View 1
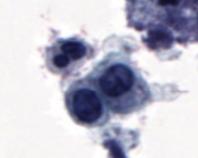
Gynecologic cytology (Pap test).
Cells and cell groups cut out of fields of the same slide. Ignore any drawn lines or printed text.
The finding here is HSV-infected cell(s).
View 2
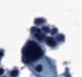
Seen here: HSV-infected cell(s) (category: organism).
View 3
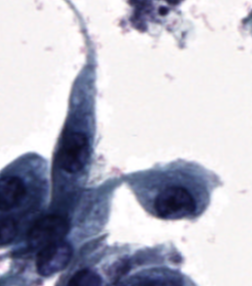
This shows squamous metaplasia.
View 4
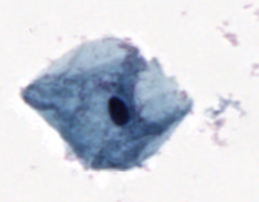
Interpretation: superficial squamous cell(s).
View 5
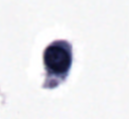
Histiocyte(s).